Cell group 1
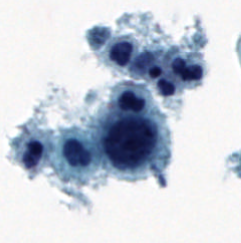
Pap test, light microscopy.
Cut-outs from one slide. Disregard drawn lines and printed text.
Finding: HSIL
Category: epithelial cell abnormality, squamous
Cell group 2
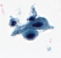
Finding: squamous metaplasia
Category: non-neoplastic finding
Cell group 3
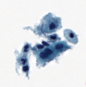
Finding: parabasal cell(s)
Category: normal cellular component
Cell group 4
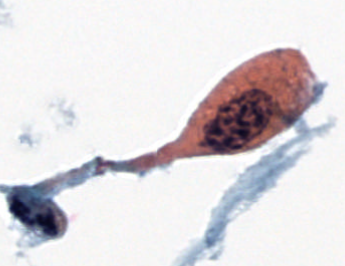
Finding: HSIL
Category: epithelial cell abnormality, squamous